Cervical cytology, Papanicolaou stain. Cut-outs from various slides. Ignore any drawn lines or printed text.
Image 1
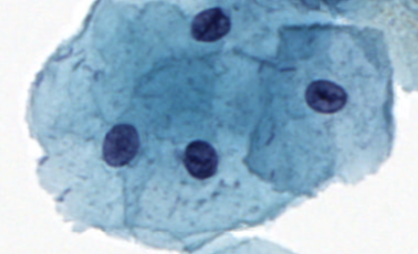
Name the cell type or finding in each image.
This shows intermediate squamous cell(s).
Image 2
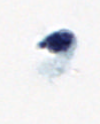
The finding here is polymorphonuclear neutrophil(s).